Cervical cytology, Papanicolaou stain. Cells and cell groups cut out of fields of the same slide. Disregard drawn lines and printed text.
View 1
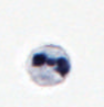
Read as polymorphonuclear neutrophil(s).
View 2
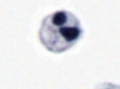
This shows polymorphonuclear neutrophil(s).
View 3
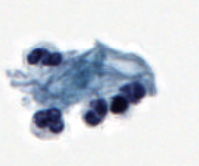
The finding here is polymorphonuclear neutrophil(s).
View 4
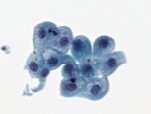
Squamous metaplasia.